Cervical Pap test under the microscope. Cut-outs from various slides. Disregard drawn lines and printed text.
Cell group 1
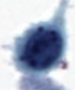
HSIL.
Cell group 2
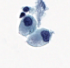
Seen here: squamous metaplasia (category: non-neoplastic finding).
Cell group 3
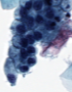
This shows endocervical glandular cell(s).
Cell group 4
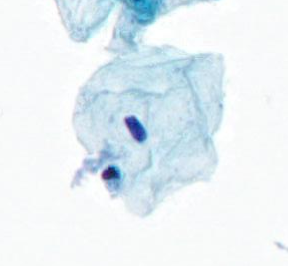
This shows superficial squamous cell(s).